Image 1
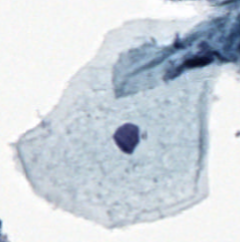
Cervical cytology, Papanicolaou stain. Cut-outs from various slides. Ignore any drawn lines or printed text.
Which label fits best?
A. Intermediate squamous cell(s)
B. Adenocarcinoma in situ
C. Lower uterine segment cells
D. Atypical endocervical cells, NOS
A. Intermediate squamous cell(s)
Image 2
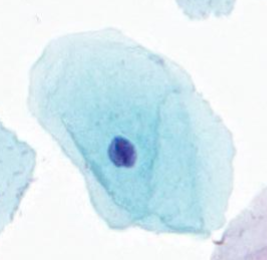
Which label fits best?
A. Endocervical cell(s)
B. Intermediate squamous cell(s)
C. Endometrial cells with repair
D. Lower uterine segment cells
B. Intermediate squamous cell(s)